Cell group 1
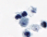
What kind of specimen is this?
Cervical Pap test under the microscope.
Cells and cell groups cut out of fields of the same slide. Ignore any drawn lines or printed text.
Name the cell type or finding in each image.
Interpretation: Trichomonas vaginalis.
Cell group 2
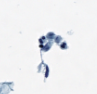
Read as Trichomonas vaginalis.
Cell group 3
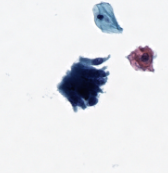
This shows endocervical cell(s).
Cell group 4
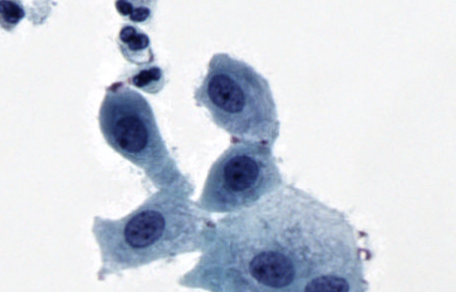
Seen here: squamous metaplasia (category: non-neoplastic finding).